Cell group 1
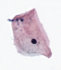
Pap test, light microscopy.
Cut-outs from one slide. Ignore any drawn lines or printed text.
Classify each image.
The finding here is superficial squamous cell(s).
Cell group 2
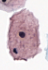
Read as superficial squamous cell(s).
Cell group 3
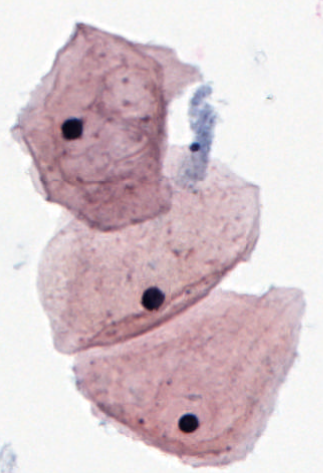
Superficial squamous cell(s). Category: normal cellular component.
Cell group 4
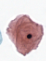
Superficial squamous cell(s). Category: normal cellular component.